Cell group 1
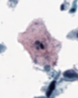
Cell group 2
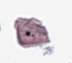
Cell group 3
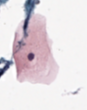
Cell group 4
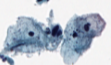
Cervical cytology, Papanicolaou stain.
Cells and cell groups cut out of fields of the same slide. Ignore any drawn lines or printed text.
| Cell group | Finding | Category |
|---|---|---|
| 1 | superficial squamous cell(s) | normal cellular component |
| 2 | superficial squamous cell(s) | normal cellular component |
| 3 | superficial squamous cell(s) | normal cellular component |
| 4 | intermediate squamous cell(s) | normal cellular component |